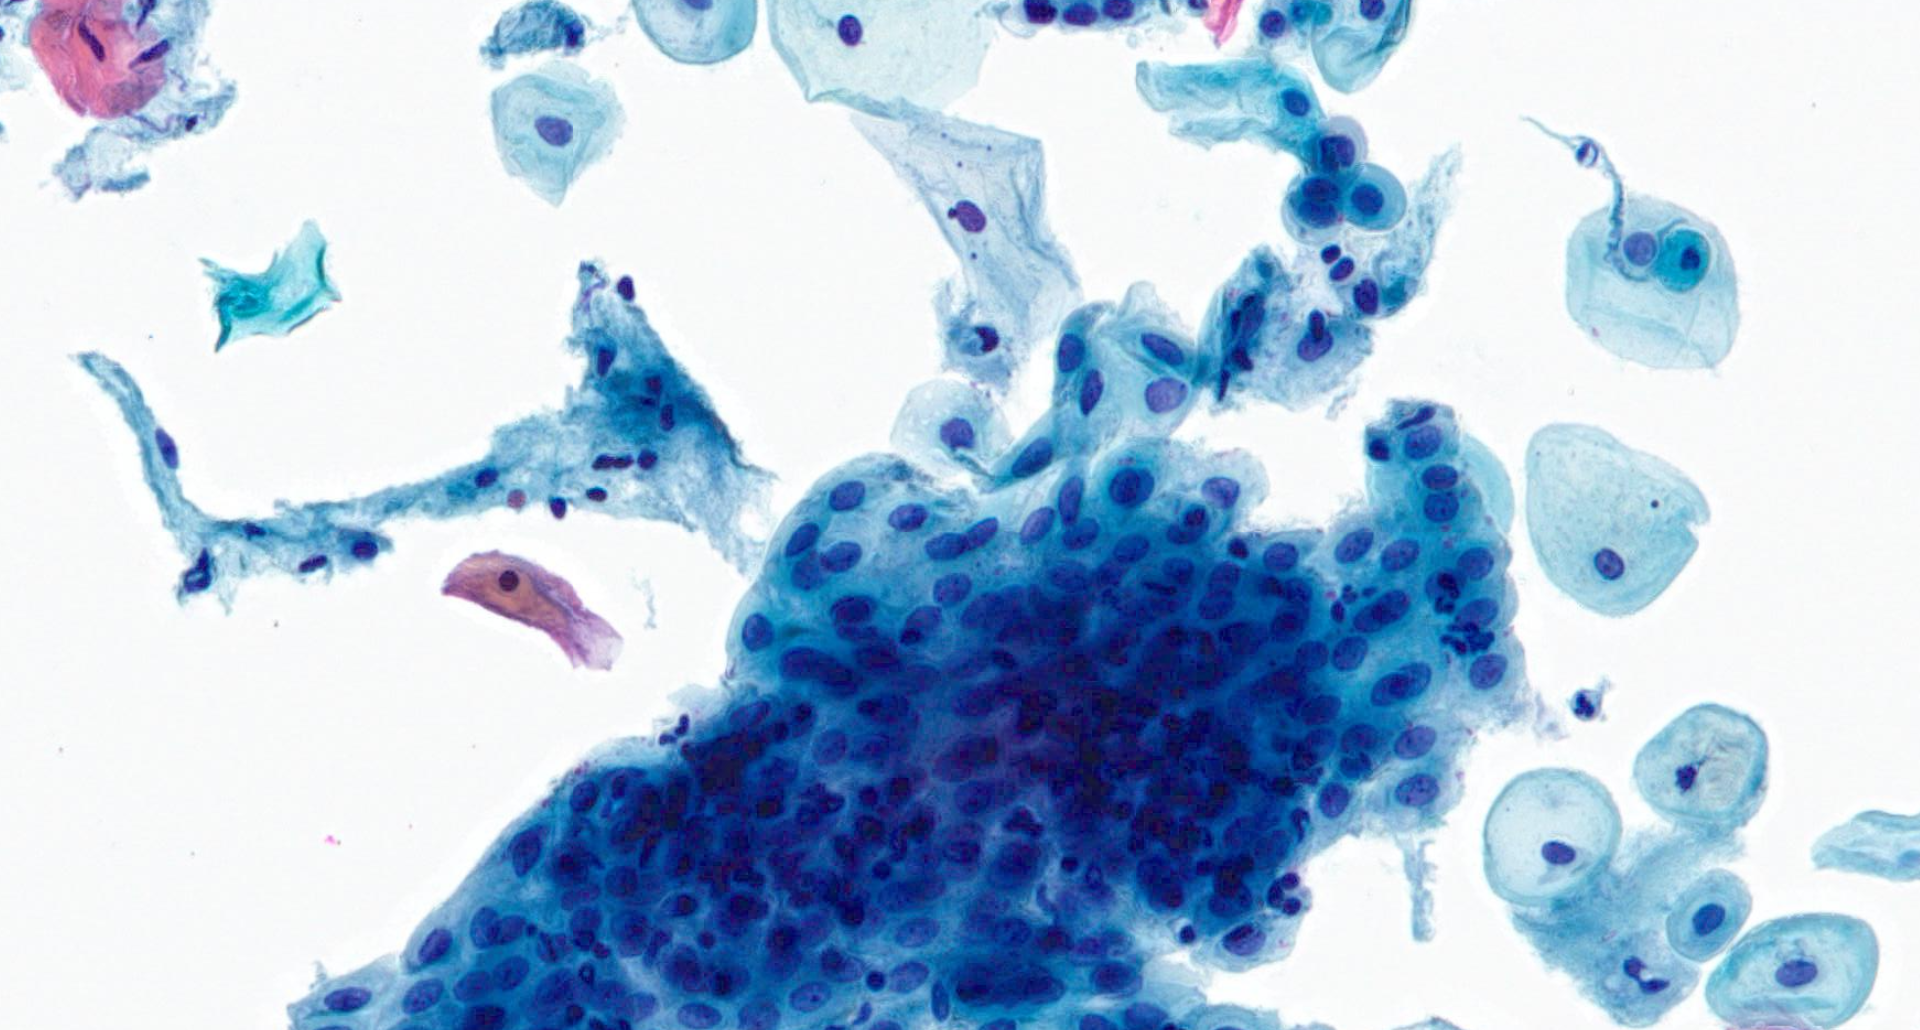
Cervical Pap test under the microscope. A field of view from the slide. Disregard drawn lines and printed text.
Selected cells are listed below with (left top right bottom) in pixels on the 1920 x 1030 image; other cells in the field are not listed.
1. Squamous metaplasia: (273 348 1577 1030)
2. Parabasal cell(s): (1131 12 1445 268)
3. Intermediate squamous cell(s): (1511 390 1735 636)
4. Parabasal cell(s): (1647 843 1769 994)